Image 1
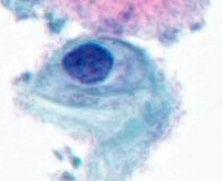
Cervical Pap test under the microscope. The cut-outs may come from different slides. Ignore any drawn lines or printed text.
Low-grade squamous intraepithelial lesion (LSIL).
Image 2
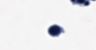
Interpretation: atypical squamous cells, cannot exclude HSIL (ASC-H).
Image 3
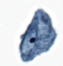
Gardnerella vaginalis.
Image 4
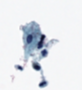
Interpretation: parabasal cell(s).